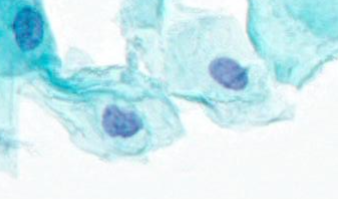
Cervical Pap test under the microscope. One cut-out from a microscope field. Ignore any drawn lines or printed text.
Seen here: intermediate squamous cell(s) (category: normal cellular component).